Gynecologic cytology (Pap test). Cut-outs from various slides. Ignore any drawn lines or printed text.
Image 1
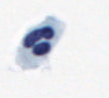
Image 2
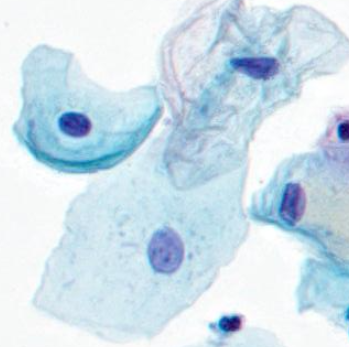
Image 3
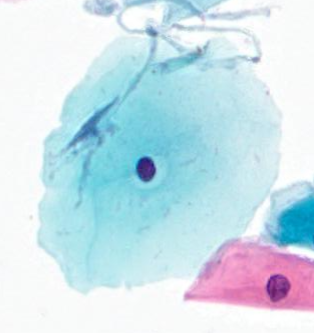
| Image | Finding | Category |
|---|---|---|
| 1 | polymorphonuclear neutrophil(s) | - |
| 2 | intermediate squamous cell(s) | normal cellular component |
| 3 | superficial squamous cell(s) | normal cellular component |